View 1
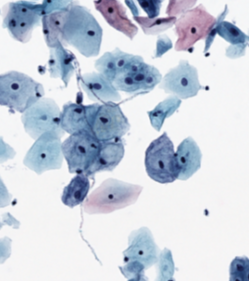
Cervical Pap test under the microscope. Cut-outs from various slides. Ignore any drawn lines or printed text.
Finding: Candida spp.
Category: organism
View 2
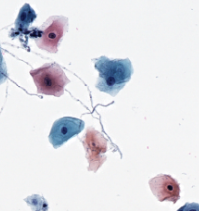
Finding: Candida spp.
Category: organism
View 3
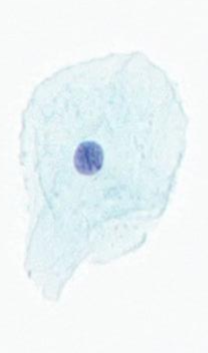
Finding: intermediate squamous cell(s)
Category: normal cellular component
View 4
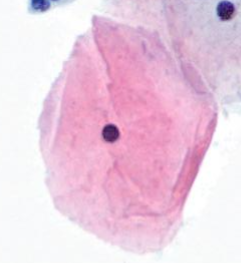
Finding: superficial squamous cell(s)
Category: normal cellular component
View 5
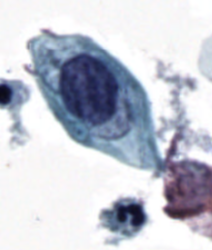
Finding: atypical squamous cells, cannot exclude HSIL (ASC-H)
Category: epithelial cell abnormality, squamous